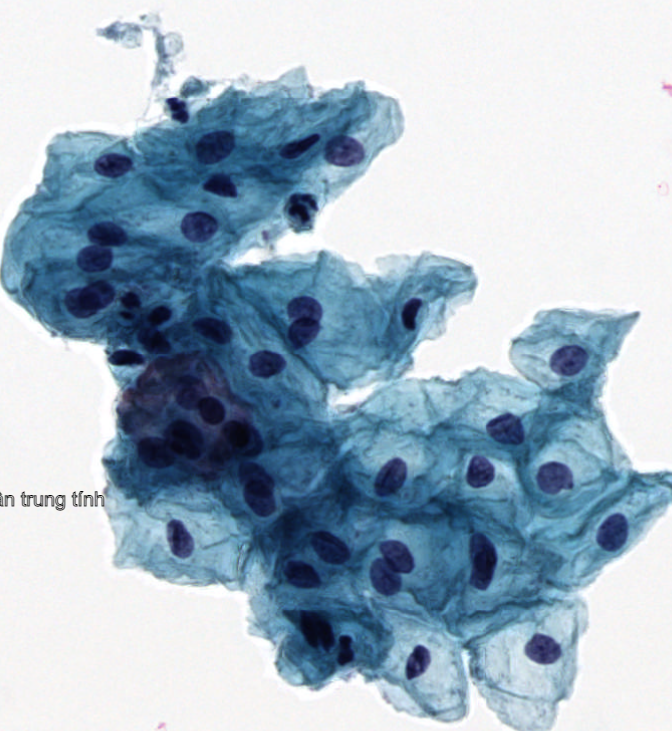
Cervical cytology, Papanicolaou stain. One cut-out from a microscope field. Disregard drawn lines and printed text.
Seen here: intermediate squamous cell(s) (category: normal cellular component).